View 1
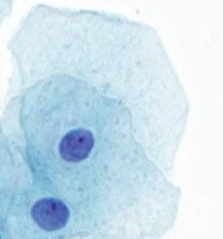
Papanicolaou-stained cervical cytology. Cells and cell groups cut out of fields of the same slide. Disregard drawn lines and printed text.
Read as intermediate squamous cell(s).
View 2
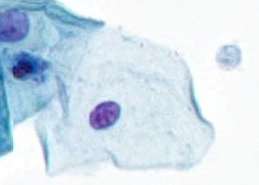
Intermediate squamous cell(s).